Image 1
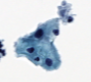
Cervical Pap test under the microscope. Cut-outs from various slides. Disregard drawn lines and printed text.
{"finding": "ASC-US", "category": "epithelial cell abnormality, squamous"}
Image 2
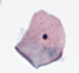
{"finding": "superficial squamous cell(s)", "category": "normal cellular component"}